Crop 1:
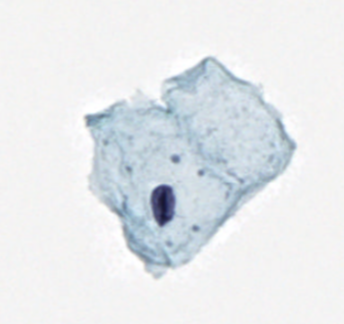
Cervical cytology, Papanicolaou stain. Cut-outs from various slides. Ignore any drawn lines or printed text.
Read as intermediate squamous cell(s).
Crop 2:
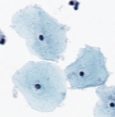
Interpretation: superficial squamous cell(s).
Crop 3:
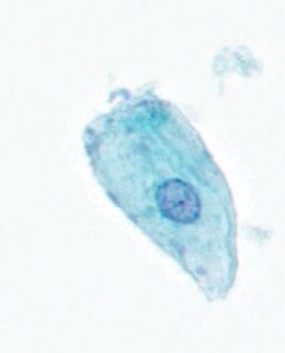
Seen here: intermediate squamous cell(s) (category: normal cellular component).
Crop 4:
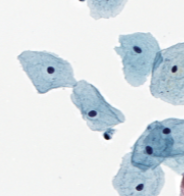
Read as intermediate squamous cell(s).
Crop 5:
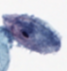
This shows Gardnerella vaginalis.
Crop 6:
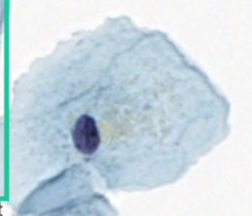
The finding here is intermediate squamous cell(s).